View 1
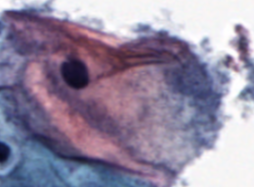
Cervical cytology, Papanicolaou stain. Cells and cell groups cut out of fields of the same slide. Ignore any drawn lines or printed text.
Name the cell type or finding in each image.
This shows superficial squamous cell(s).
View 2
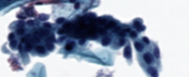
Read as endocervical cell(s).
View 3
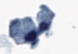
Seen here: endocervical cell(s) (category: normal cellular component).
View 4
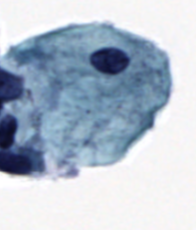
The finding here is intermediate squamous cell(s).
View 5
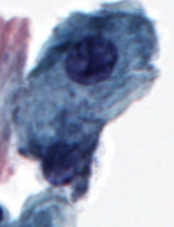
Atypical squamous cells of undetermined significance (ASC-US).